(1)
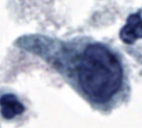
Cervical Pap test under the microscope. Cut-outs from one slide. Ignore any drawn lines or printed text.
This shows endometrial cells.
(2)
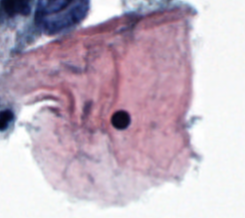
Read as superficial squamous cell(s).
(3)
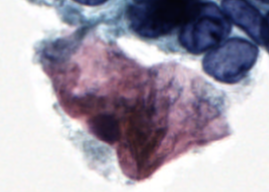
Superficial squamous cell(s). Category: normal cellular component.
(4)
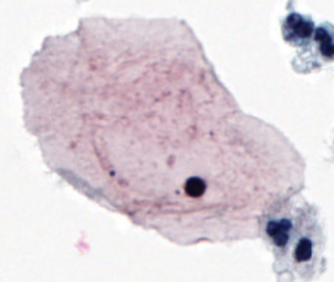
Read as superficial squamous cell(s).